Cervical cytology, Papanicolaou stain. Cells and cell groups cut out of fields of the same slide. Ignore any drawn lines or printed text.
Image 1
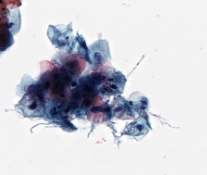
Read as Candida spp.
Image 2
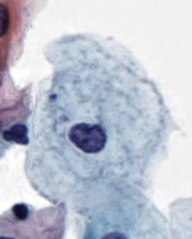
Intermediate squamous cell(s).
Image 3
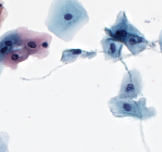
Interpretation: Candida spp.